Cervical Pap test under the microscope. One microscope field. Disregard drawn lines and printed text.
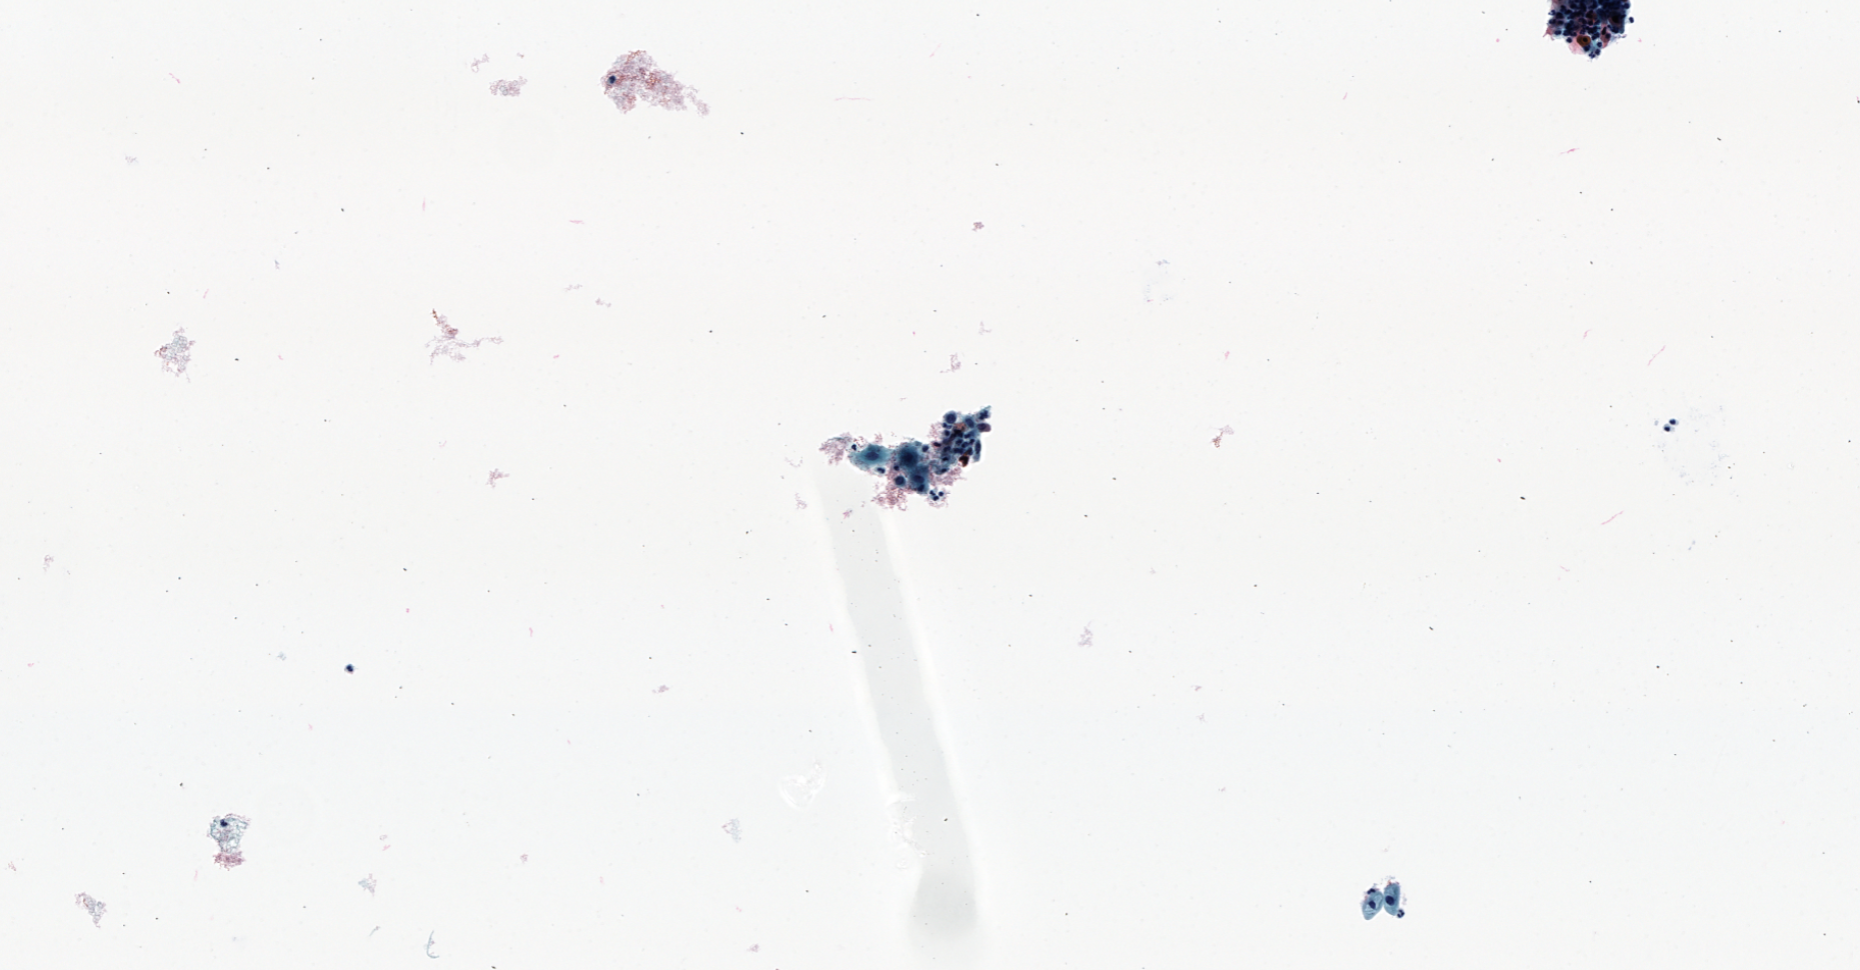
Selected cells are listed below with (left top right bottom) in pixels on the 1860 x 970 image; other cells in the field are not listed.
1. Atypical squamous cells, cannot exclude HSIL (ASC-H): (1554 14 1623 75)